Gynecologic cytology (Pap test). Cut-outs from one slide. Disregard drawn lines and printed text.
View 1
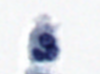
Read as neutrophil(s).
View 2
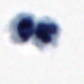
The finding here is neutrophil(s).
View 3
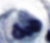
Neutrophil(s).